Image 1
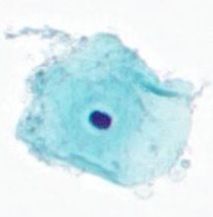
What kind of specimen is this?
Gynecologic cytology (Pap test).
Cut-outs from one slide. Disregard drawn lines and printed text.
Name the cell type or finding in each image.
Superficial squamous cell(s). Category: normal cellular component.
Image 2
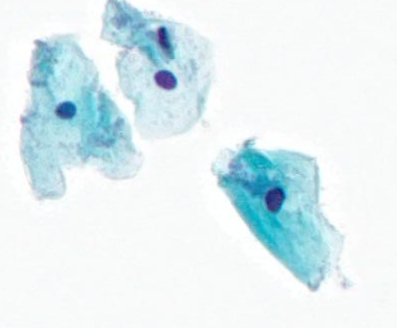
Read as intermediate squamous cell(s).
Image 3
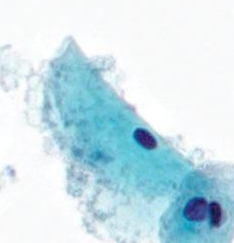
Gardnerella vaginalis (shift in flora suggestive of bacterial vaginosis).
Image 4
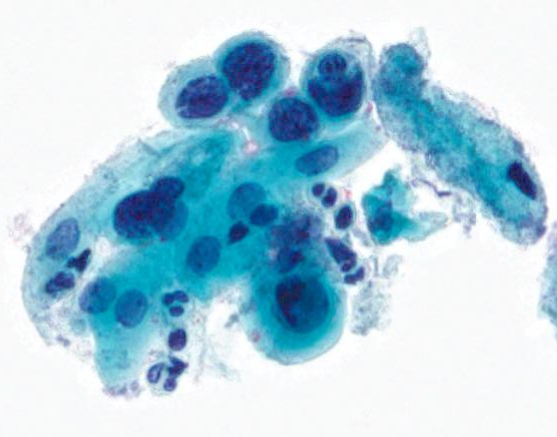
High-grade squamous intraepithelial lesion (HSIL). Category: epithelial cell abnormality, squamous.